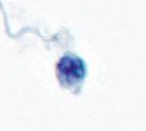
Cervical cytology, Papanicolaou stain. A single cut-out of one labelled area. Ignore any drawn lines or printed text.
Read as neutrophil(s).